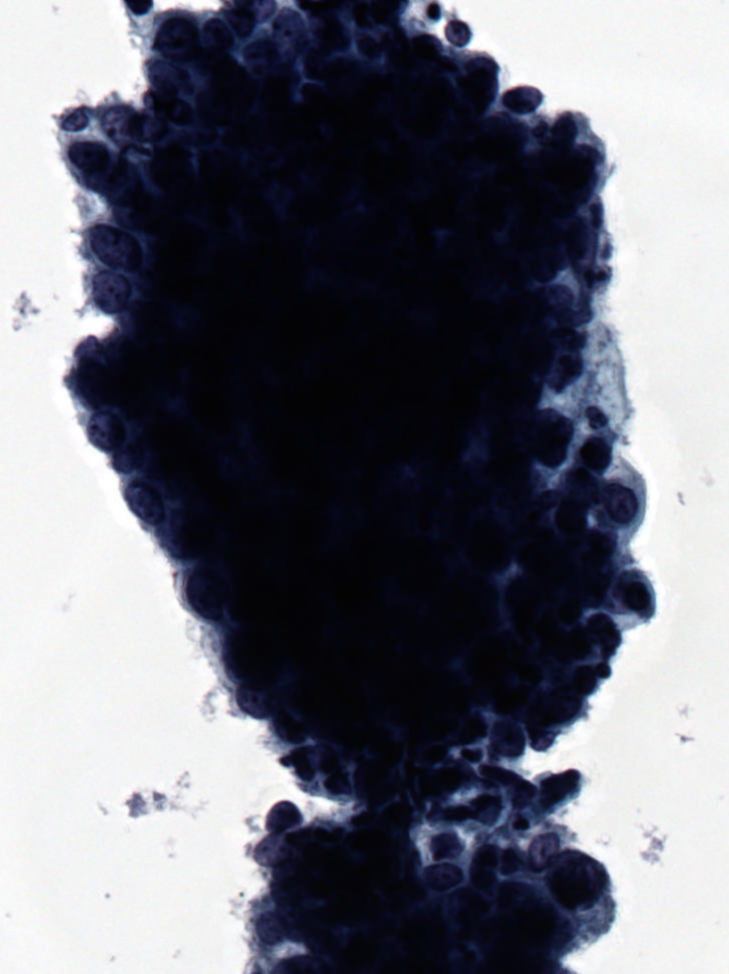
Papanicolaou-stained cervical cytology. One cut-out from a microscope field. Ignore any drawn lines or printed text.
Finding: endocervical glandular cell(s)
Category: normal cellular component